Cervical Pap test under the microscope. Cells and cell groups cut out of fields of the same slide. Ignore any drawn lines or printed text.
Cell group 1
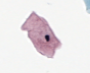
{"finding": "superficial squamous cell(s)", "category": "normal cellular component"}
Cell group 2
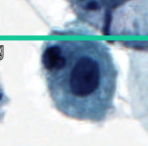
{"finding": "squamous metaplasia", "category": "non-neoplastic finding"}
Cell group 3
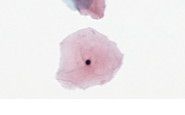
{"finding": "superficial squamous cell(s)", "category": "normal cellular component"}